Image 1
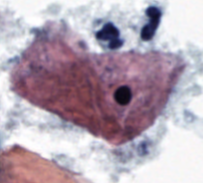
Pap test, light microscopy.
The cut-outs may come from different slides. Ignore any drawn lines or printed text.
Superficial squamous cell(s).
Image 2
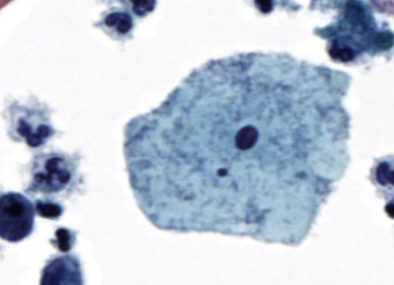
This shows Gardnerella vaginalis.
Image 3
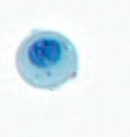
This shows parabasal cell(s).
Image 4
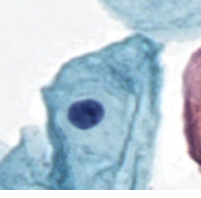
The finding here is intermediate squamous cell(s).
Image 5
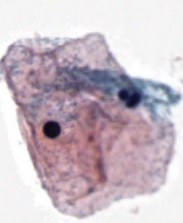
Superficial squamous cell(s). Category: normal cellular component.